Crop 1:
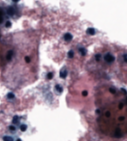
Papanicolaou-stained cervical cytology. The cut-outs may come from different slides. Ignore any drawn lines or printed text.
Interpretation: shift in flora suggestive of bacterial vaginosis.
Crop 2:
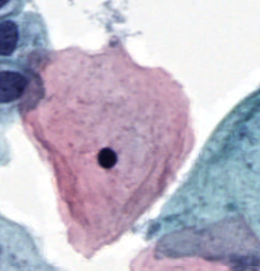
This shows superficial squamous cell(s).
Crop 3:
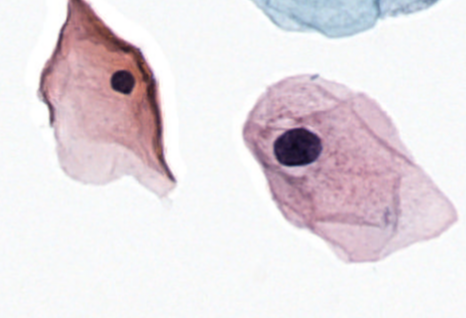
Seen here: superficial squamous cell(s) (category: normal cellular component).
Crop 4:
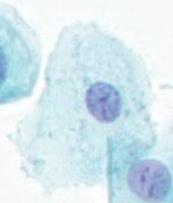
Read as intermediate squamous cell(s).
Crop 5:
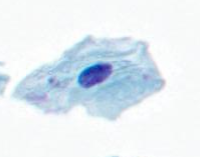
Seen here: intermediate squamous cell(s) (category: normal cellular component).
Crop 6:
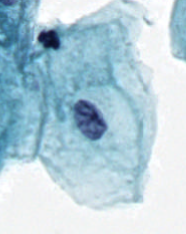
Intermediate squamous cell(s).
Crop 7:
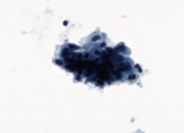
Seen here: endocervical cells with repair (category: non-neoplastic finding).
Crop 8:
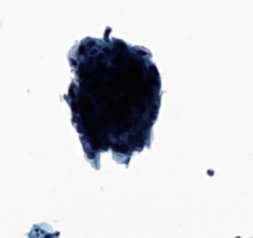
Read as LSIL.